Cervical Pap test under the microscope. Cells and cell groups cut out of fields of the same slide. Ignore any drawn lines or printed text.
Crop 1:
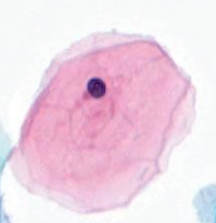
This shows superficial squamous cell(s).
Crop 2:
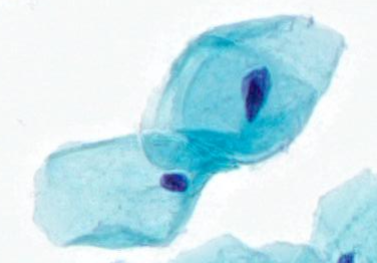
Read as intermediate squamous cell(s).
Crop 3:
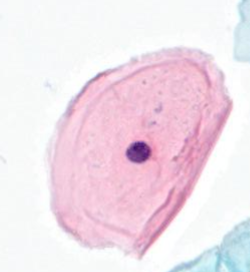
Interpretation: superficial squamous cell(s).
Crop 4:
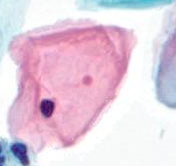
Seen here: superficial squamous cell(s) (category: normal cellular component).
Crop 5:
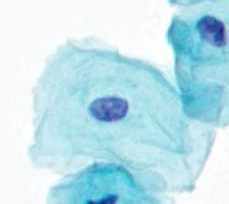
Interpretation: intermediate squamous cell(s).